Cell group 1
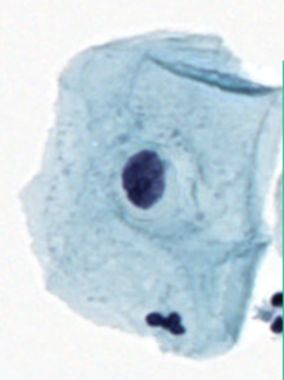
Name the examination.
Cervical cytology, Papanicolaou stain.
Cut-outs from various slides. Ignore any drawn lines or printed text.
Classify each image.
The finding here is intermediate squamous cell(s).
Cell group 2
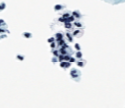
The finding here is neutrophil(s).
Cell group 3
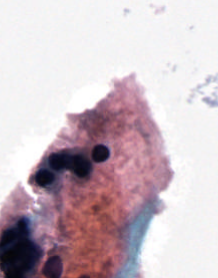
Read as superficial squamous cell(s).
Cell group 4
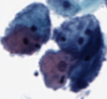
This shows Gardnerella vaginalis.
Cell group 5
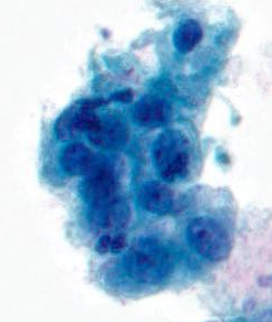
Endocervical glandular cell(s).